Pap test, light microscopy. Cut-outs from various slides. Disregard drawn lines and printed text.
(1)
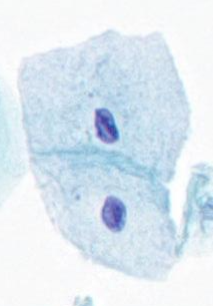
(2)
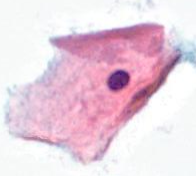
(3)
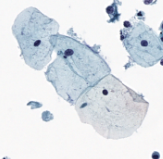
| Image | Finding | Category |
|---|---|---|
| 1 | intermediate squamous cell(s) | normal cellular component |
| 2 | superficial squamous cell(s) | normal cellular component |
| 3 | superficial squamous cell(s) | normal cellular component |